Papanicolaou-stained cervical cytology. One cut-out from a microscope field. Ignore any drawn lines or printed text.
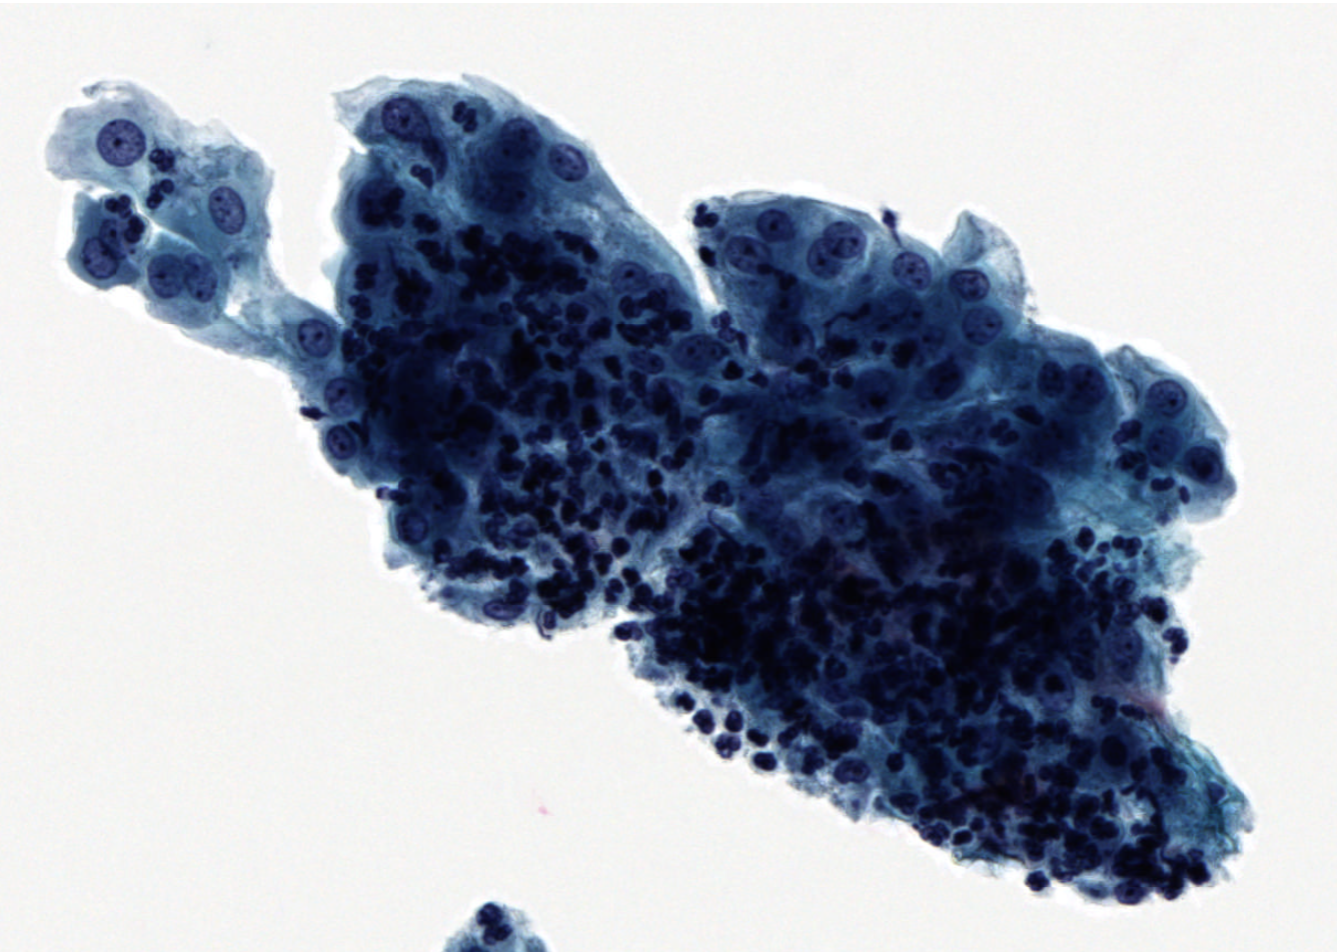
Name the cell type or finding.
The finding here is endocervical cells with repair.